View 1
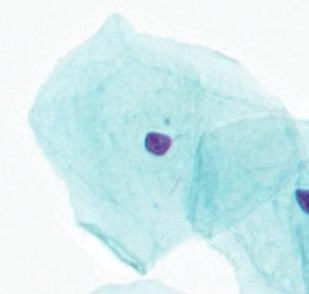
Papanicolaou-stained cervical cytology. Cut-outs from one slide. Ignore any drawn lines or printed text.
This shows superficial squamous cell(s).
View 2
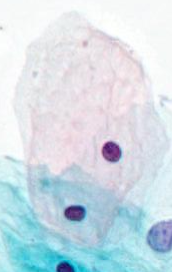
This shows superficial squamous cell(s).
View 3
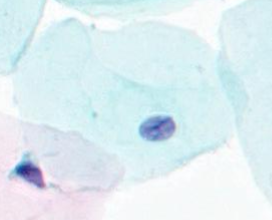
Seen here: intermediate squamous cell(s) (category: normal cellular component).
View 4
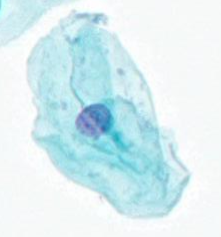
This shows intermediate squamous cell(s).
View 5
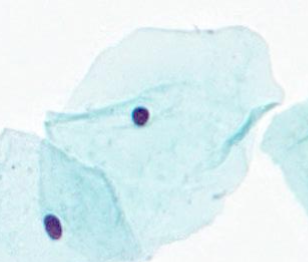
This shows superficial squamous cell(s).
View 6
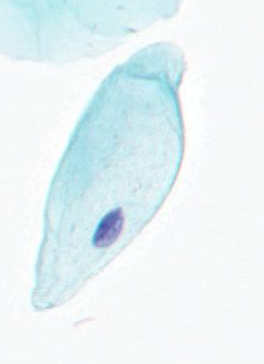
Intermediate squamous cell(s).
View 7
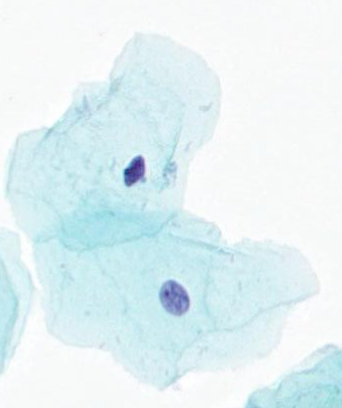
Intermediate squamous cell(s). Category: normal cellular component.
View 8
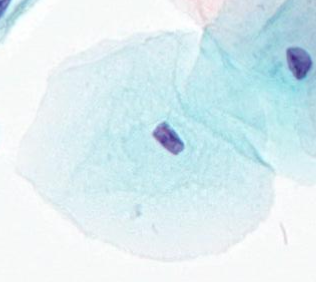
Seen here: intermediate squamous cell(s) (category: normal cellular component).